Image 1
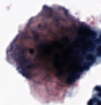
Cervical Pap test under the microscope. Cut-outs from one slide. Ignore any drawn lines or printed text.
Finding: Gardnerella vaginalis (shift in flora suggestive of bacterial vaginosis)
Category: organism
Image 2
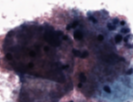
Finding: Gardnerella vaginalis (shift in flora suggestive of bacterial vaginosis)
Category: organism
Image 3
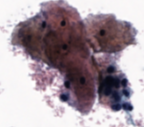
Finding: Gardnerella vaginalis (shift in flora suggestive of bacterial vaginosis)
Category: organism
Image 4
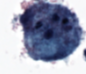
Finding: Gardnerella vaginalis (shift in flora suggestive of bacterial vaginosis)
Category: organism
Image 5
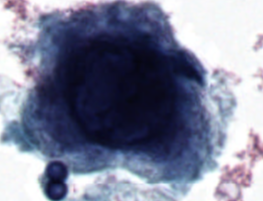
Finding: cell(s) infected with herpes simplex virus (HSV)
Category: organism
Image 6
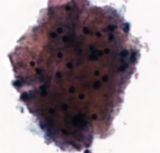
Finding: Gardnerella vaginalis (shift in flora suggestive of bacterial vaginosis)
Category: organism